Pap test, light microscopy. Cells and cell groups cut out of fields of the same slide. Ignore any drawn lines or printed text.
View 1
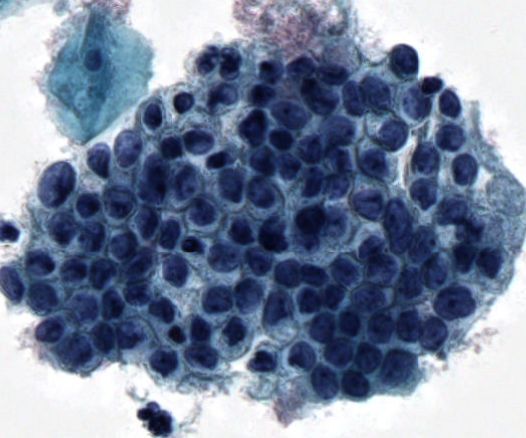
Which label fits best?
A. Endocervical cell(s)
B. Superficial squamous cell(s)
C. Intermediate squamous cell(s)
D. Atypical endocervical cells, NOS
A. Endocervical cell(s)
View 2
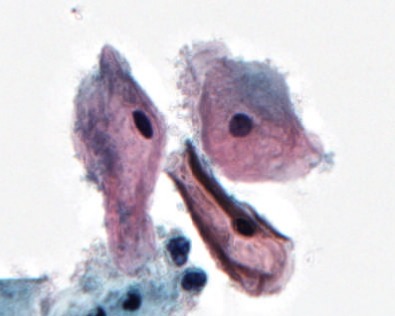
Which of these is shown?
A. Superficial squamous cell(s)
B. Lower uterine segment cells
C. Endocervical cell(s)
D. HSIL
A. Superficial squamous cell(s)